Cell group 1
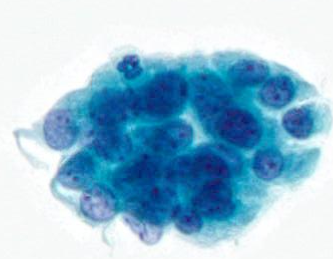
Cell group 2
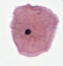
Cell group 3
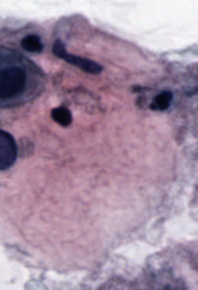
Cervical cytology, Papanicolaou stain.
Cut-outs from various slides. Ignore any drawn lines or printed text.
Cell group 1: high-grade squamous intraepithelial lesion (HSIL)
Cell group 2: superficial squamous cell(s)
Cell group 3: superficial squamous cell(s)